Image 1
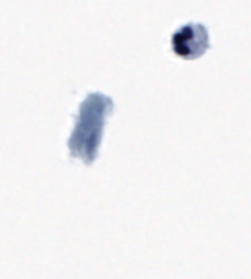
Cervical Pap test under the microscope.
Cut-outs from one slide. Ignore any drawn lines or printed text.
Read as Trichomonas vaginalis.
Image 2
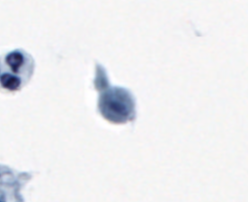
Interpretation: Trichomonas vaginalis.
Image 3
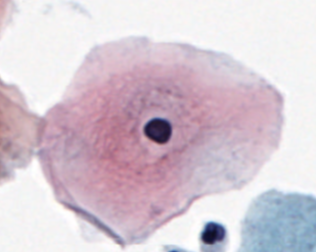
Interpretation: superficial squamous cell(s).